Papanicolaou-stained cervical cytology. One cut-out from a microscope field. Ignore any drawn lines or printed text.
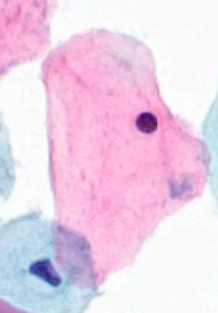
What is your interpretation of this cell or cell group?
Superficial squamous cell(s).